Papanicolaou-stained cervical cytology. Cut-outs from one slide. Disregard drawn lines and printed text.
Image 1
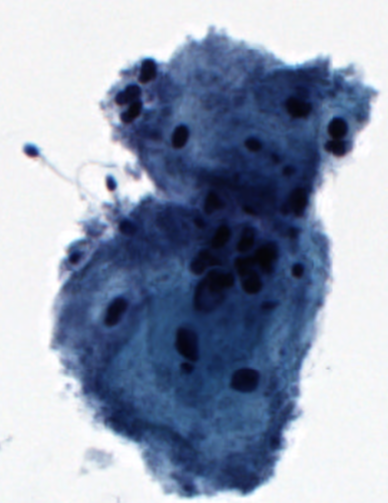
Gardnerella vaginalis (shift in flora suggestive of bacterial vaginosis).
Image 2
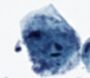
The finding here is Gardnerella vaginalis (shift in flora suggestive of bacterial vaginosis).
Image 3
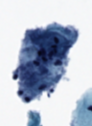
Seen here: Gardnerella vaginalis (shift in flora suggestive of bacterial vaginosis) (category: organism).
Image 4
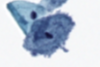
Seen here: Gardnerella vaginalis (shift in flora suggestive of bacterial vaginosis) (category: organism).
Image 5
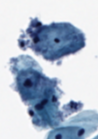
Seen here: Gardnerella vaginalis (shift in flora suggestive of bacterial vaginosis) (category: organism).
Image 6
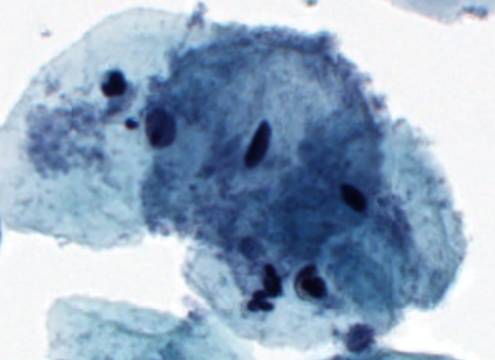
This shows Gardnerella vaginalis (shift in flora suggestive of bacterial vaginosis).
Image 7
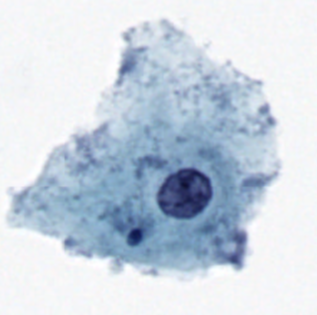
This shows Gardnerella vaginalis (shift in flora suggestive of bacterial vaginosis).
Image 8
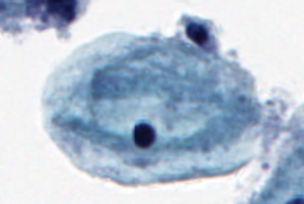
This shows Gardnerella vaginalis (shift in flora suggestive of bacterial vaginosis).